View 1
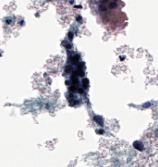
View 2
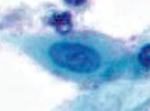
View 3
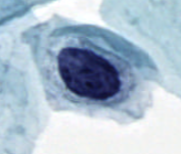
Papanicolaou-stained cervical cytology.
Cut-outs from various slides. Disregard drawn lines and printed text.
{"view_1": "HSIL", "view_2": "ASC-H", "view_3": "ASC-H"}